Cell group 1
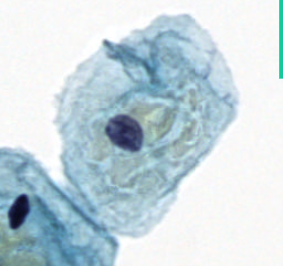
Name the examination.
Cervical Pap test under the microscope.
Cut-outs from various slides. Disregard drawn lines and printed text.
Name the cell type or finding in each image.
Interpretation: intermediate squamous cell(s).
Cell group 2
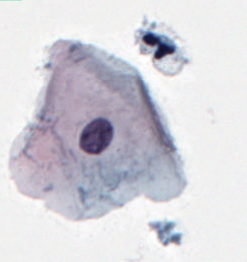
Seen here: superficial squamous cell(s) (category: normal cellular component).
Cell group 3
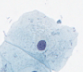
Seen here: squamous cell(s) with repair (category: non-neoplastic finding).
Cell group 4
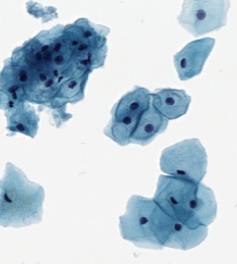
This shows intermediate squamous cell(s).